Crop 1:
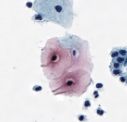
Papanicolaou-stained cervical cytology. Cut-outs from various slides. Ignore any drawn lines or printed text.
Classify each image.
Squamous cell(s) with a perinuclear halo.
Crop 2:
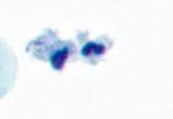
Interpretation: polymorphonuclear neutrophil(s).
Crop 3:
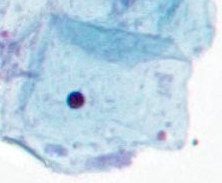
Interpretation: superficial squamous cell(s).